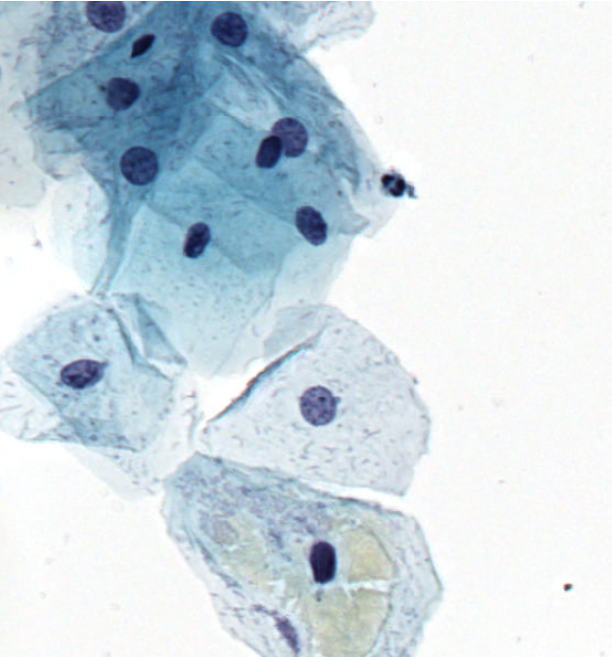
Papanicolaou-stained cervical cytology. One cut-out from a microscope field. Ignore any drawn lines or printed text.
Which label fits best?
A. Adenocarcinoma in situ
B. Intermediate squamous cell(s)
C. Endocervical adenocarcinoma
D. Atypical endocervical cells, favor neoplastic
B. Intermediate squamous cell(s)